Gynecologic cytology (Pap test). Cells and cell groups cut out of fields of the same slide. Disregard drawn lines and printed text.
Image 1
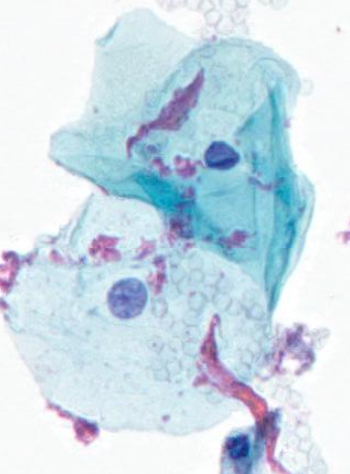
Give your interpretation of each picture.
The finding here is intermediate squamous cell(s).
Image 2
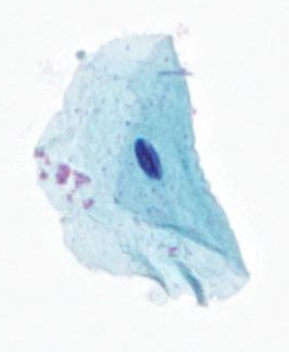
Superficial squamous cell(s).
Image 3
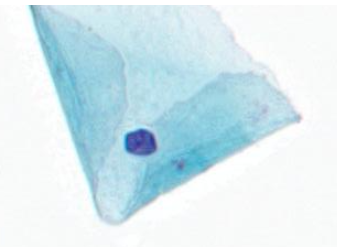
This shows intermediate squamous cell(s).
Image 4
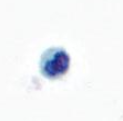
The finding here is neutrophil(s).
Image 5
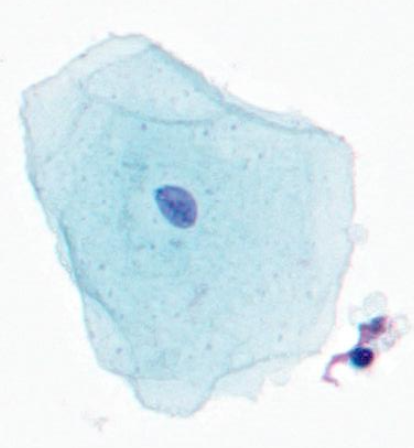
Read as intermediate squamous cell(s).
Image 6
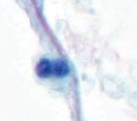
This shows neutrophil(s).
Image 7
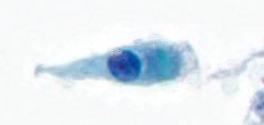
Endocervical cell(s). Category: normal cellular component.
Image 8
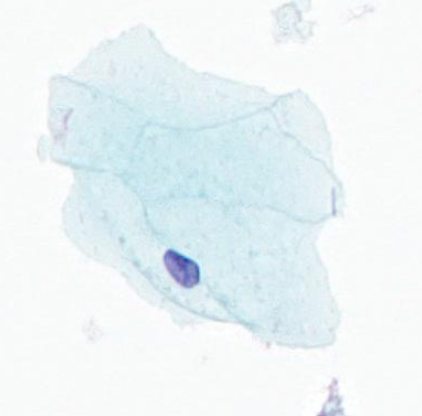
Seen here: intermediate squamous cell(s) (category: normal cellular component).